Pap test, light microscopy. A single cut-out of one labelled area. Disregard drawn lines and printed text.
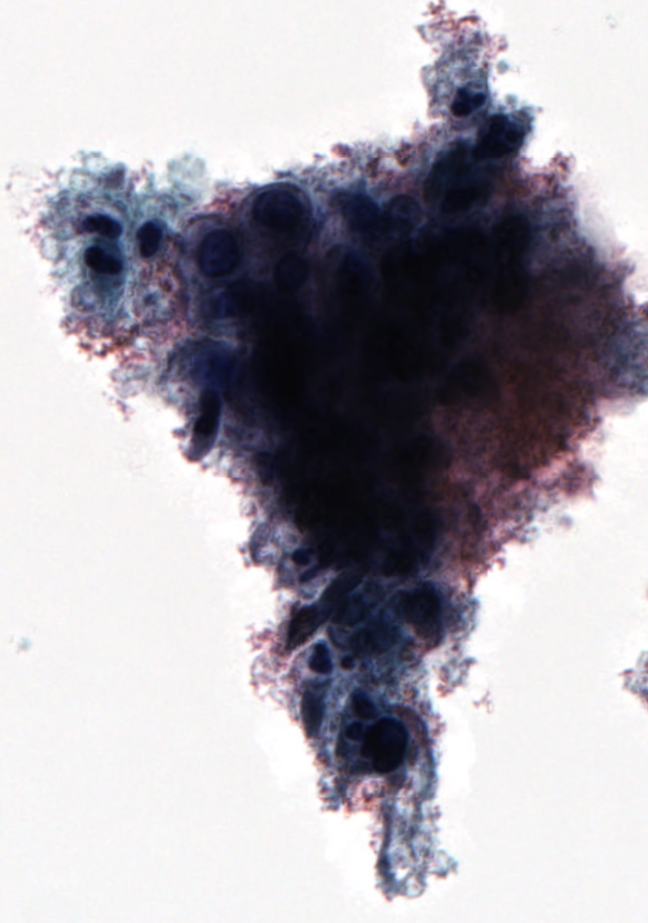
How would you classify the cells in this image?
Squamous cell carcinoma (SCC). Category: epithelial cell abnormality, squamous.